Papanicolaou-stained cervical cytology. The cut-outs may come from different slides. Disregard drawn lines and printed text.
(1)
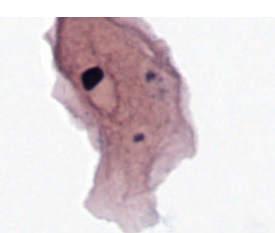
The finding here is superficial squamous cell(s).
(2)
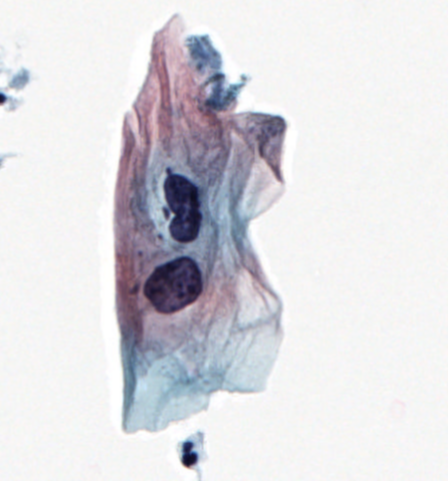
This shows ASC-US.
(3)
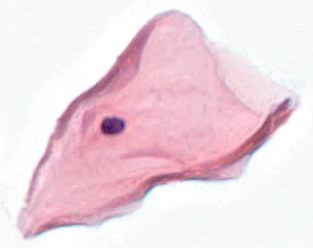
Read as superficial squamous cell(s).
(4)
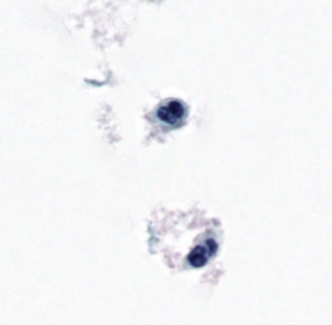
Read as neutrophil(s).
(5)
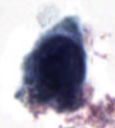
Seen here: cell(s) infected with herpes simplex virus (HSV) (category: organism).
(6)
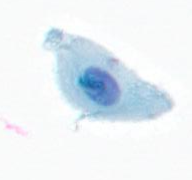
Interpretation: squamous metaplasia.
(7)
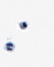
This shows neutrophil(s).
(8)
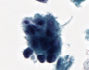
The finding here is high-grade squamous intraepithelial lesion (HSIL).